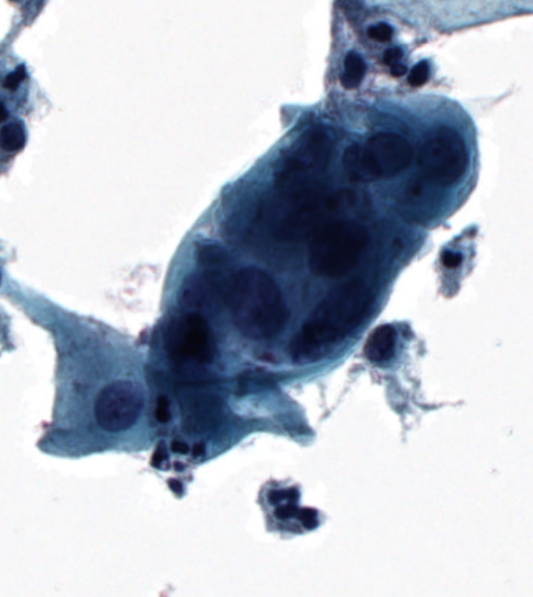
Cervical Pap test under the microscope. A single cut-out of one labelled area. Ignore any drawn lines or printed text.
Squamous metaplasia.